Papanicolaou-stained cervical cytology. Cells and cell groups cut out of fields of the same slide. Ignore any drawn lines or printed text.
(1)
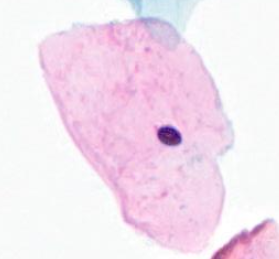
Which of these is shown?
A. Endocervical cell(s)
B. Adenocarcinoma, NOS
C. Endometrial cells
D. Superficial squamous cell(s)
D. Superficial squamous cell(s)
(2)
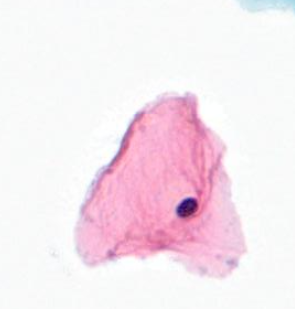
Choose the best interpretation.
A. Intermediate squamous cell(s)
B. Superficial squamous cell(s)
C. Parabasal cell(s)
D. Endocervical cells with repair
B. Superficial squamous cell(s)
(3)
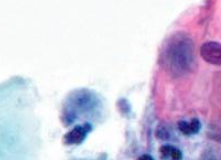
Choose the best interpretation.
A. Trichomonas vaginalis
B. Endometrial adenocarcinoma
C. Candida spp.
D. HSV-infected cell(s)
A. Trichomonas vaginalis